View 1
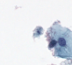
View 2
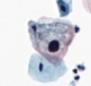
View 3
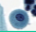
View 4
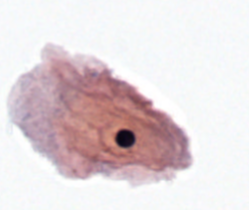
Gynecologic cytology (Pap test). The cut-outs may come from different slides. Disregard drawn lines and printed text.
View 1: Trichomonas vaginalis
View 2: low-grade squamous intraepithelial lesion (LSIL)
View 3: squamous metaplasia
View 4: superficial squamous cell(s)